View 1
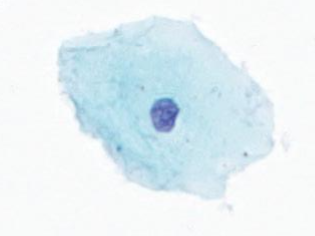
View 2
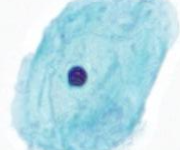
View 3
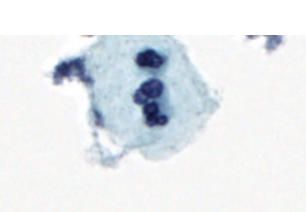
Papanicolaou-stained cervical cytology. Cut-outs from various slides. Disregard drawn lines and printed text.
View 1: intermediate squamous cell(s)
View 2: superficial squamous cell(s)
View 3: intermediate squamous cell(s)